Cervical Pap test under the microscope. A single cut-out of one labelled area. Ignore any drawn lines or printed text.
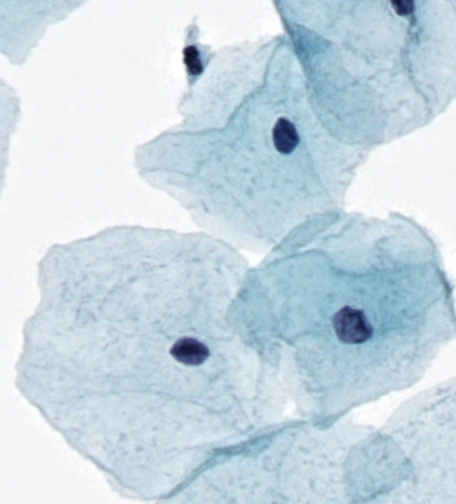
Read as intermediate squamous cell(s).